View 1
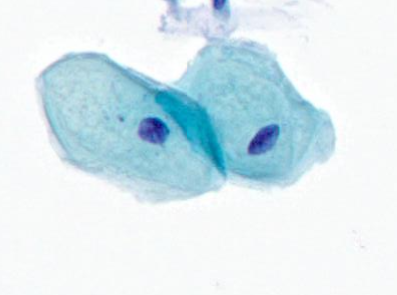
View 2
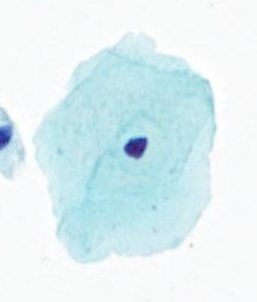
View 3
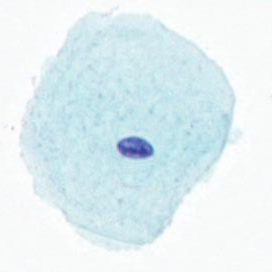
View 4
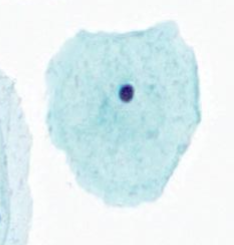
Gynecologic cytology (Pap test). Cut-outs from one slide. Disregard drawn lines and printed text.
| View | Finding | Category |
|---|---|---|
| 1 | intermediate squamous cell(s) | normal cellular component |
| 2 | superficial squamous cell(s) | normal cellular component |
| 3 | intermediate squamous cell(s) | normal cellular component |
| 4 | superficial squamous cell(s) | normal cellular component |